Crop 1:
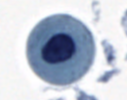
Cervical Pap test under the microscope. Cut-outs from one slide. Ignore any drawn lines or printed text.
Finding: parabasal cell(s)
Category: normal cellular component
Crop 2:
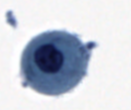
Finding: parabasal cell(s)
Category: normal cellular component
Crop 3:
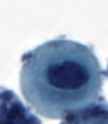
Finding: parabasal cell(s)
Category: normal cellular component
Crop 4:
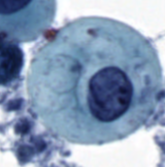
Finding: squamous cell(s) with repair
Category: non-neoplastic finding